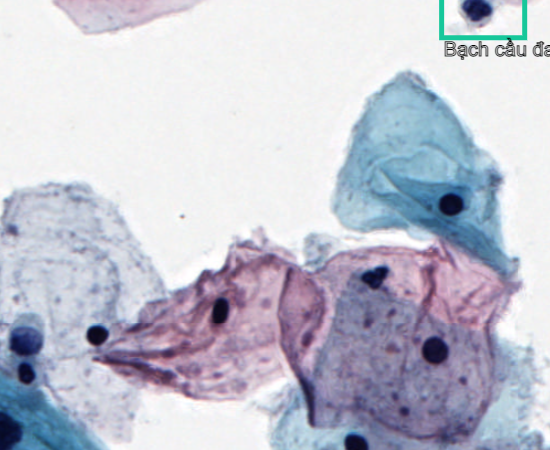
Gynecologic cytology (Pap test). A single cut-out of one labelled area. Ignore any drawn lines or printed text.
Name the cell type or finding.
Superficial squamous cell(s).